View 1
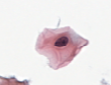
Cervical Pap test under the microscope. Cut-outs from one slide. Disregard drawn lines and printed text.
{"finding": "superficial squamous cell(s)", "category": "normal cellular component"}
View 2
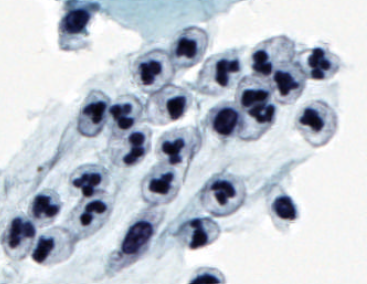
{"finding": "neutrophil(s)"}
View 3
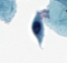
{"finding": "squamous metaplasia", "category": "non-neoplastic finding"}
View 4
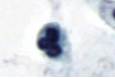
{"finding": "neutrophil(s)"}
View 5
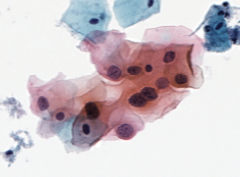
{"finding": "LSIL", "category": "epithelial cell abnormality, squamous"}
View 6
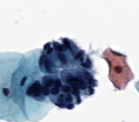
{"finding": "endocervical cell(s)", "category": "normal cellular component"}